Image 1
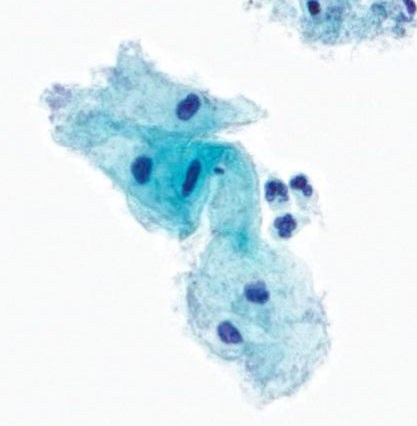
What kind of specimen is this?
Cervical Pap test under the microscope.
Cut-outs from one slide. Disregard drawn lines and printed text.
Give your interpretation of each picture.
Interpretation: intermediate squamous cell(s).
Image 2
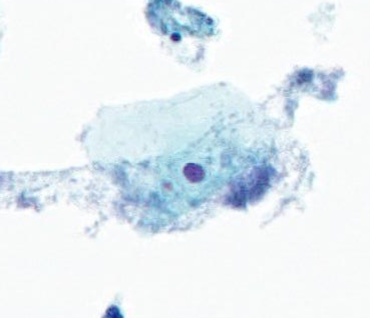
Interpretation: superficial squamous cell(s).
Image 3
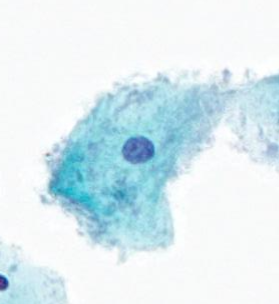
The finding here is Gardnerella vaginalis (shift in flora suggestive of bacterial vaginosis).
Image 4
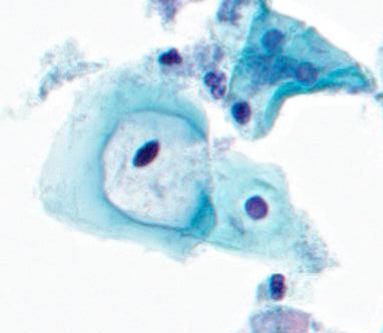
Atypical squamous cells of undetermined significance (ASC-US).
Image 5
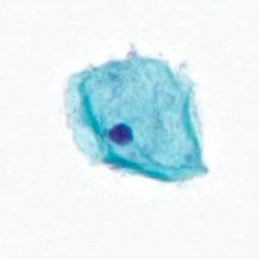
Interpretation: superficial squamous cell(s).
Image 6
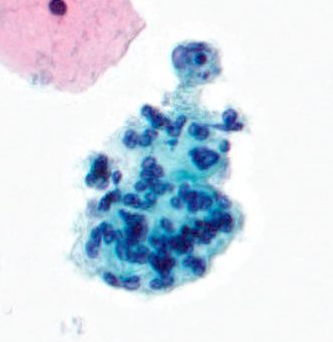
The finding here is neutrophil(s).
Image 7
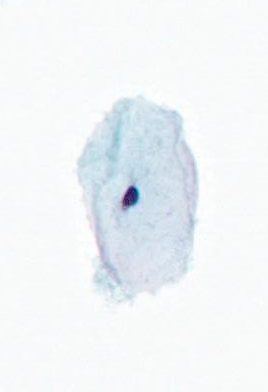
Superficial squamous cell(s).
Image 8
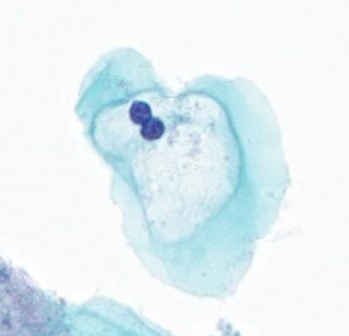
Low-grade squamous intraepithelial lesion (LSIL). Category: epithelial cell abnormality, squamous.